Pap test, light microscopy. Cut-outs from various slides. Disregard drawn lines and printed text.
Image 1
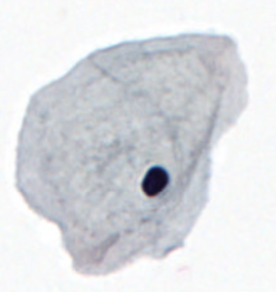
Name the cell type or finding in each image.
Superficial squamous cell(s). Category: normal cellular component.
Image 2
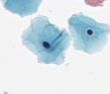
Interpretation: intermediate squamous cell(s).
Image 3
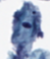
Seen here: Gardnerella vaginalis (category: organism).
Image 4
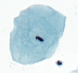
Read as superficial squamous cell(s).
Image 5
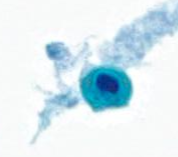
Squamous metaplasia. Category: non-neoplastic finding.